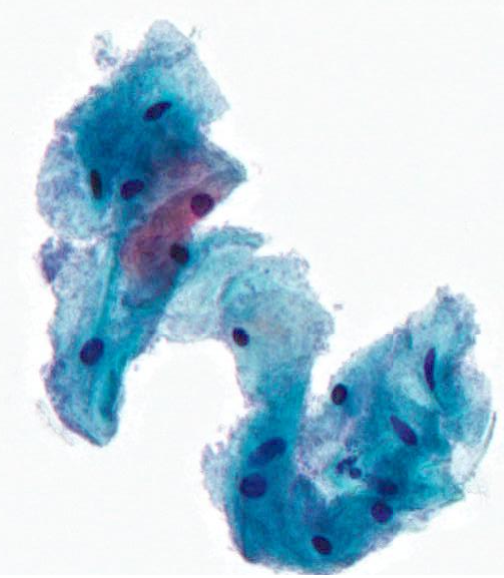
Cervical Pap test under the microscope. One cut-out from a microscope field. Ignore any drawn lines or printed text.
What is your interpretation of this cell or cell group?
Read as intermediate squamous cell(s).